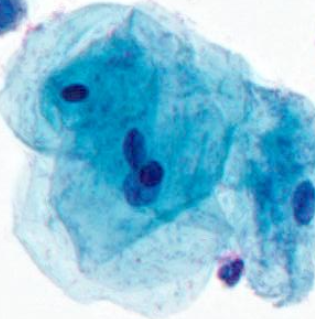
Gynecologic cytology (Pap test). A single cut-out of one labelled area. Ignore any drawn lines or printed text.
The finding here is superficial squamous cell(s).